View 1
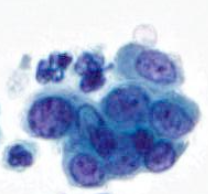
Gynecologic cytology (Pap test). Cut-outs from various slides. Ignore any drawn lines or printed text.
The finding here is endocervical cell(s).
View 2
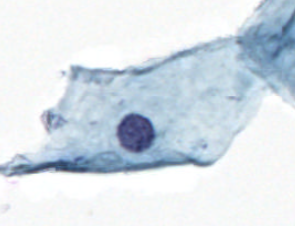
Interpretation: intermediate squamous cell(s).
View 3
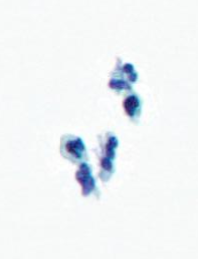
Interpretation: neutrophil(s).